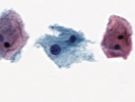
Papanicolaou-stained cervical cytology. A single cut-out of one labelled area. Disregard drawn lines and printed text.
Shift in flora suggestive of bacterial vaginosis.